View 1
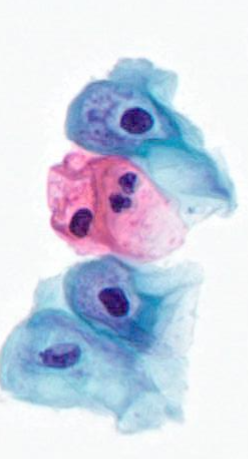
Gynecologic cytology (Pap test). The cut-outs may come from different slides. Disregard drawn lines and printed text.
This shows ASC-US.
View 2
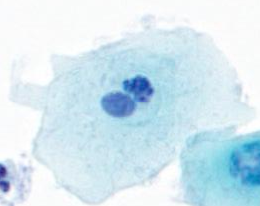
Seen here: intermediate squamous cell(s) (category: normal cellular component).
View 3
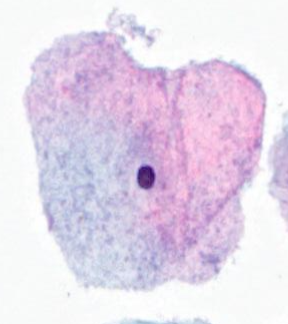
Gardnerella vaginalis (shift in flora suggestive of bacterial vaginosis).
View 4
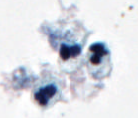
Read as neutrophil(s).
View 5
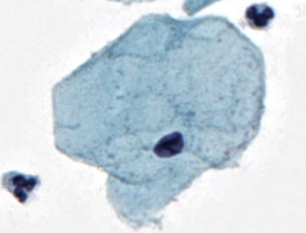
The finding here is superficial squamous cell(s).
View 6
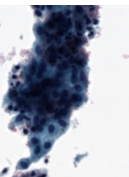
Squamous metaplasia.
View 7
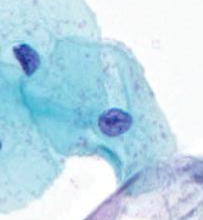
Interpretation: intermediate squamous cell(s).
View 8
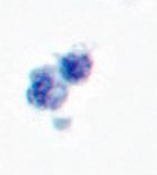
Neutrophil(s).